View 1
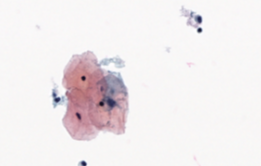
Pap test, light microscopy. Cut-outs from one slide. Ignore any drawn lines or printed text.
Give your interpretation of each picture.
Read as superficial squamous cell(s).
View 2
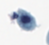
Seen here: LSIL (category: epithelial cell abnormality, squamous).
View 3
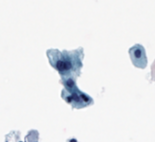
Seen here: intermediate squamous cell(s) (category: normal cellular component).
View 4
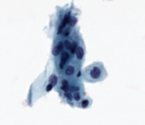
LSIL.
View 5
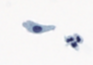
Read as LSIL.
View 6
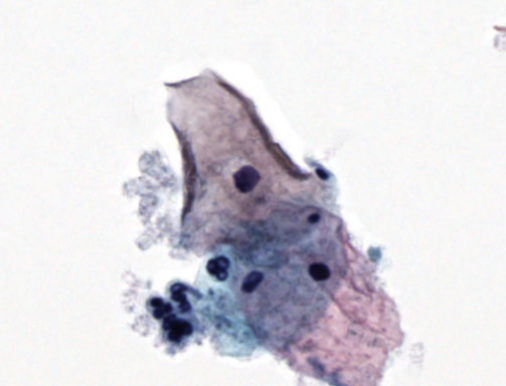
Interpretation: superficial squamous cell(s).